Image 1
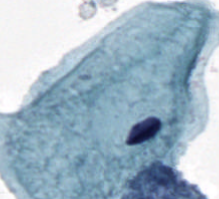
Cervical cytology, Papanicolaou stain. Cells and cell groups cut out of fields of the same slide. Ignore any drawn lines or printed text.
Interpretation: intermediate squamous cell(s).
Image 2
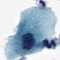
Atypical squamous cells of undetermined significance (ASC-US). Category: epithelial cell abnormality, squamous.
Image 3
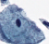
Intermediate squamous cell(s). Category: normal cellular component.
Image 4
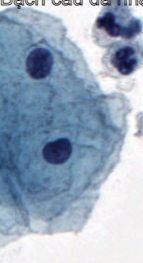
Seen here: intermediate squamous cell(s) (category: normal cellular component).
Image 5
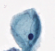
Read as intermediate squamous cell(s).
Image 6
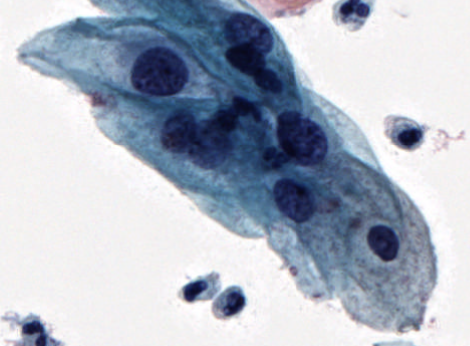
This shows atypical squamous cells of undetermined significance (ASC-US).